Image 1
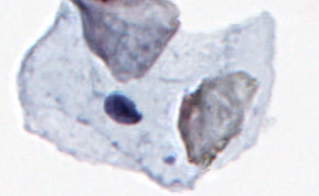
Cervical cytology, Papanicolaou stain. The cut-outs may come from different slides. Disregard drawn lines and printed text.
{"finding": "intermediate squamous cell(s)", "category": "normal cellular component"}
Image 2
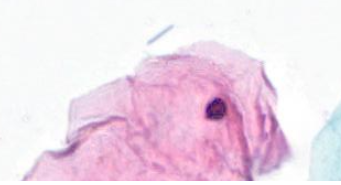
{"finding": "superficial squamous cell(s)", "category": "normal cellular component"}
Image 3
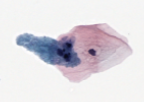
{"finding": "superficial squamous cell(s)", "category": "normal cellular component"}
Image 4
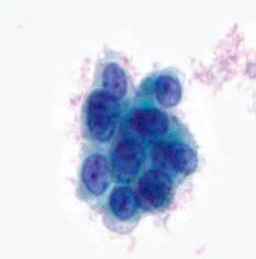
{"finding": "endocervical cell(s)", "category": "normal cellular component"}